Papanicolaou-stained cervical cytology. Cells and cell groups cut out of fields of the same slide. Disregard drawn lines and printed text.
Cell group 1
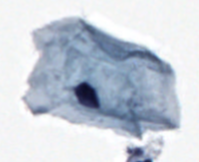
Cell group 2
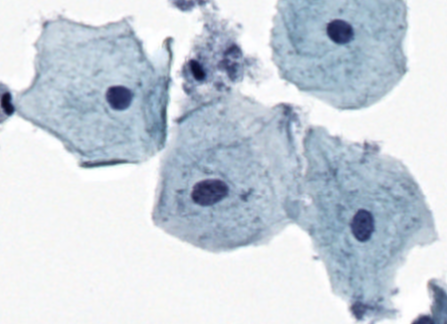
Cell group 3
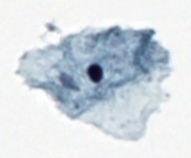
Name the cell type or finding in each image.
Cell group 1: intermediate squamous cell(s)
Cell group 2: intermediate squamous cell(s)
Cell group 3: superficial squamous cell(s)